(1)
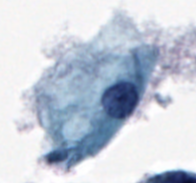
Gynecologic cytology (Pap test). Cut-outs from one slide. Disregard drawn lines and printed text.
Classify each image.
The finding here is intermediate squamous cell(s).
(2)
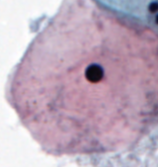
The finding here is superficial squamous cell(s).
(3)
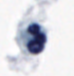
Polymorphonuclear neutrophil(s).
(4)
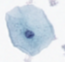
Intermediate squamous cell(s).